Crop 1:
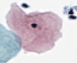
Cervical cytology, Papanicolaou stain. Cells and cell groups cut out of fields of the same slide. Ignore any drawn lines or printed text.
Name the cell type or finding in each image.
Superficial squamous cell(s). Category: normal cellular component.
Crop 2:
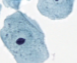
This shows intermediate squamous cell(s).
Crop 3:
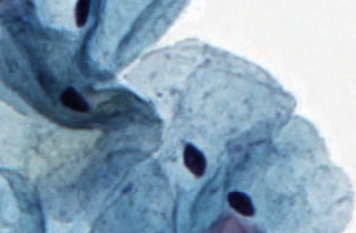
Seen here: intermediate squamous cell(s) (category: normal cellular component).
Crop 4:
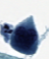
HSV-infected cell(s).
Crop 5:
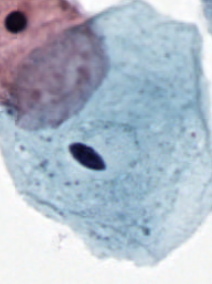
Interpretation: intermediate squamous cell(s).